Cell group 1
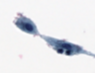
Cervical Pap test under the microscope.
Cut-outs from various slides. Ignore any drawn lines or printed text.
Interpretation: squamous metaplasia.
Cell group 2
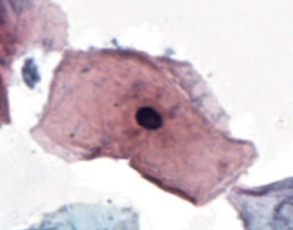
Superficial squamous cell(s). Category: normal cellular component.
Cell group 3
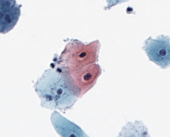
Interpretation: squamous cell(s) with a perinuclear halo.
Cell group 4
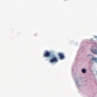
Neutrophil(s).